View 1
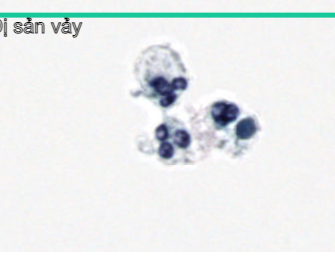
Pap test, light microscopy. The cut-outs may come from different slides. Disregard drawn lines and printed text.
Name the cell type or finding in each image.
Interpretation: polymorphonuclear neutrophil(s).
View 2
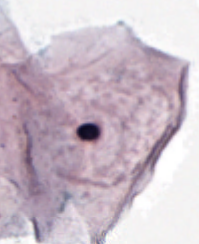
Superficial squamous cell(s). Category: normal cellular component.